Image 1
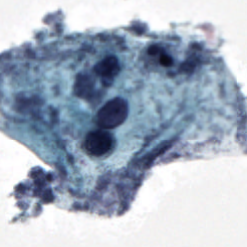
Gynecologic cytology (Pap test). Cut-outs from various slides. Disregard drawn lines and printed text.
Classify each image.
The finding here is superficial squamous cell(s).
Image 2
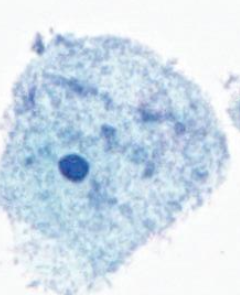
Interpretation: shift in flora suggestive of bacterial vaginosis.
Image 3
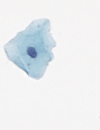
This shows intermediate squamous cell(s).
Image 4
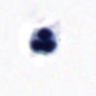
Interpretation: polymorphonuclear neutrophil(s).
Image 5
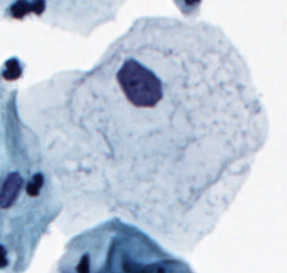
Read as intermediate squamous cell(s).